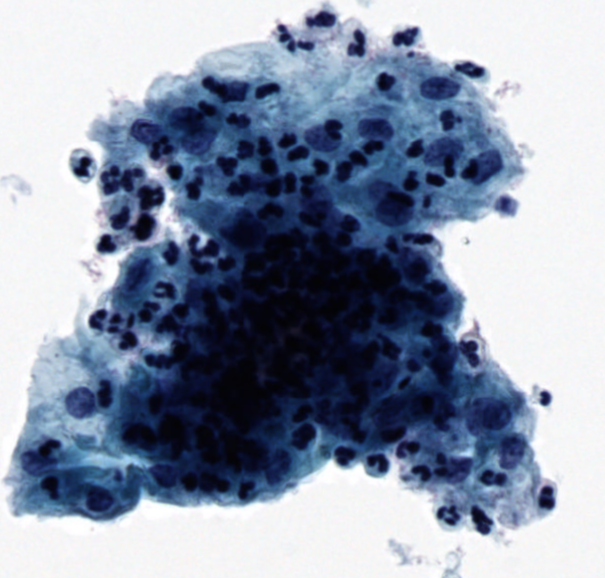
Cervical Pap test under the microscope.
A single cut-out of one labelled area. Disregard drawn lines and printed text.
Polymorphonuclear neutrophil(s).